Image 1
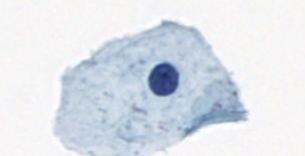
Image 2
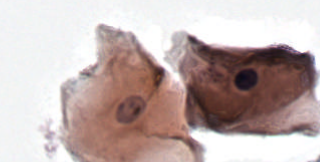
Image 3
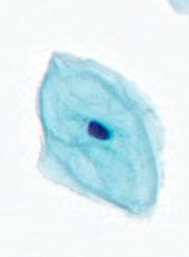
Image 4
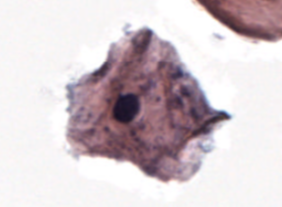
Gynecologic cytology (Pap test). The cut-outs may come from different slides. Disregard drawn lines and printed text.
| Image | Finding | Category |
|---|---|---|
| 1 | intermediate squamous cell(s) | normal cellular component |
| 2 | squamous cell(s) with repair | non-neoplastic finding |
| 3 | superficial squamous cell(s) | normal cellular component |
| 4 | superficial squamous cell(s) | normal cellular component |